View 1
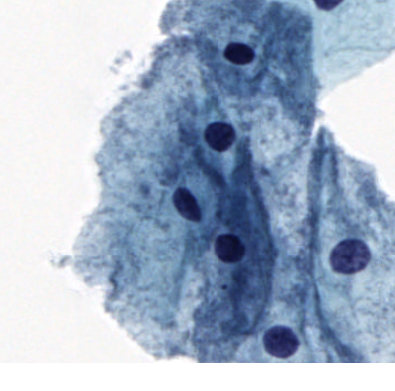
Cervical cytology, Papanicolaou stain.
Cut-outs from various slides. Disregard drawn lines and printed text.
Gardnerella vaginalis. Category: organism.
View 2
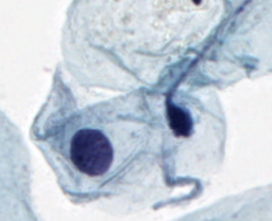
Seen here: intermediate squamous cell(s) (category: normal cellular component).
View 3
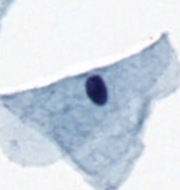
The finding here is intermediate squamous cell(s).
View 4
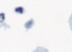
Interpretation: Trichomonas vaginalis.
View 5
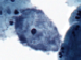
The finding here is Gardnerella vaginalis.